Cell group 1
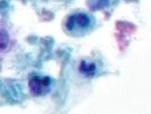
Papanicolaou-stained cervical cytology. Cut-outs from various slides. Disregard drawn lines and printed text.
Neutrophil(s).
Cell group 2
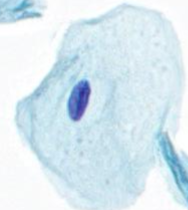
This shows superficial squamous cell(s).
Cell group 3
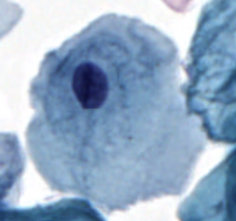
Interpretation: intermediate squamous cell(s).
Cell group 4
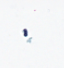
This shows neutrophil(s).
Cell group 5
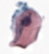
Interpretation: keratotic change.
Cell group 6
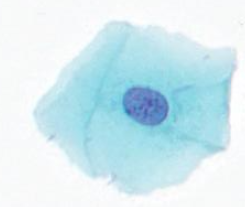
Intermediate squamous cell(s). Category: normal cellular component.
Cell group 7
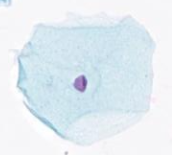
Read as intermediate squamous cell(s).
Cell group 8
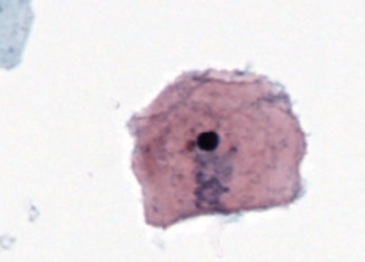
Interpretation: superficial squamous cell(s).